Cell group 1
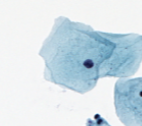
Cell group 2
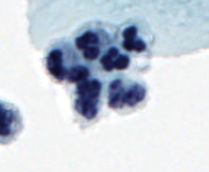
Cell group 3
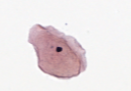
Papanicolaou-stained cervical cytology.
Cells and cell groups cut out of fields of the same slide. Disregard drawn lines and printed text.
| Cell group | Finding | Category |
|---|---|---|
| 1 | intermediate squamous cell(s) | normal cellular component |
| 2 | polymorphonuclear neutrophil(s) | - |
| 3 | superficial squamous cell(s) | normal cellular component |